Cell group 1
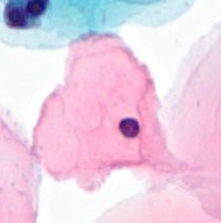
Cervical cytology, Papanicolaou stain.
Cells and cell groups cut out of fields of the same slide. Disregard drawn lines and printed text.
Finding: superficial squamous cell(s)
Category: normal cellular component
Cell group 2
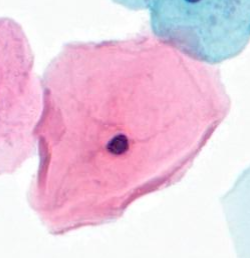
Finding: superficial squamous cell(s)
Category: normal cellular component
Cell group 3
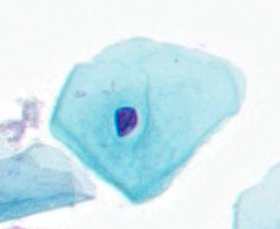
Finding: intermediate squamous cell(s)
Category: normal cellular component
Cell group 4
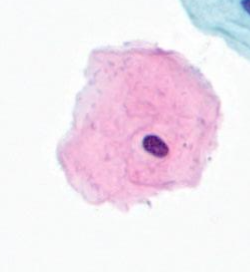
Finding: superficial squamous cell(s)
Category: normal cellular component